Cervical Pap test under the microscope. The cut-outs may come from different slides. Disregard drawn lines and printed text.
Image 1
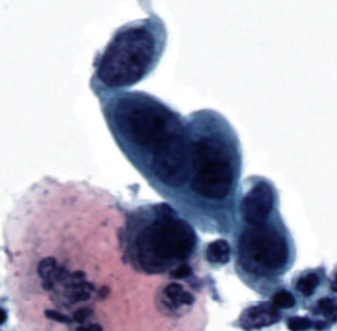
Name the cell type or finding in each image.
This shows HSIL.
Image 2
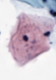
The finding here is superficial squamous cell(s).
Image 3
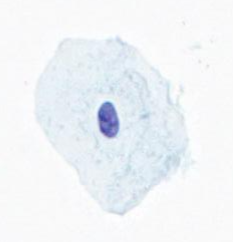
This shows intermediate squamous cell(s).
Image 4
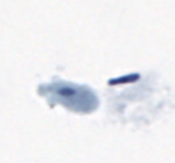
Read as Trichomonas vaginalis.
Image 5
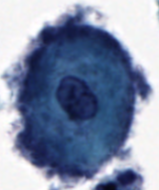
The finding here is shift in flora suggestive of bacterial vaginosis.
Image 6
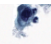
Atypical squamous cells, cannot exclude HSIL (ASC-H).
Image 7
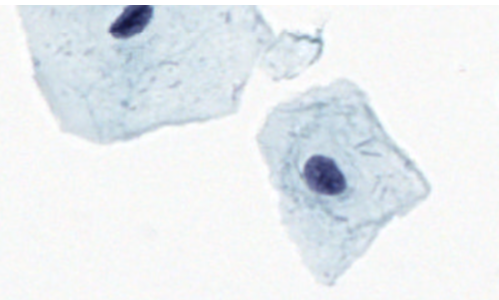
The finding here is intermediate squamous cell(s).
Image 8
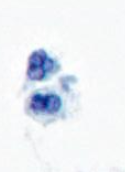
Read as neutrophil(s).